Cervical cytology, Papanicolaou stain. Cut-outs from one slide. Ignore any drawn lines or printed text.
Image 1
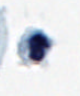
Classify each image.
Polymorphonuclear neutrophil(s).
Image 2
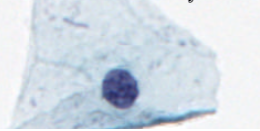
Intermediate squamous cell(s). Category: normal cellular component.
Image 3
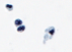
Polymorphonuclear neutrophil(s).